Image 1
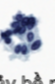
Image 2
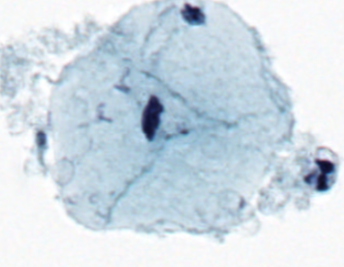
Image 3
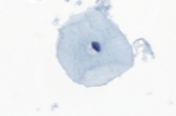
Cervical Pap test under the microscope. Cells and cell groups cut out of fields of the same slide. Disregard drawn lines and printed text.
Image 1: endocervical cell(s)
Image 2: superficial squamous cell(s)
Image 3: superficial squamous cell(s)